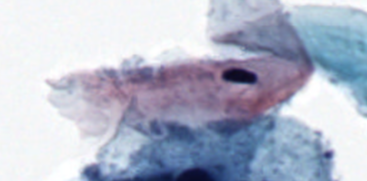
Pap test, light microscopy.
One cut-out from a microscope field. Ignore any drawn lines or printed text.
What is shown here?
The finding here is superficial squamous cell(s).